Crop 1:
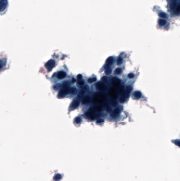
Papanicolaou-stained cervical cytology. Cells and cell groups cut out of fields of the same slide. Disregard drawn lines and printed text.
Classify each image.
Parabasal cell(s).
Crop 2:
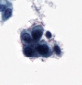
ASC-H. Category: epithelial cell abnormality, squamous.
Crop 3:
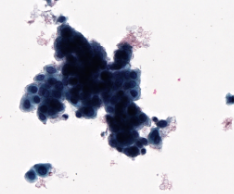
Interpretation: ASC-H.
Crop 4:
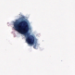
High-grade squamous intraepithelial lesion (HSIL).